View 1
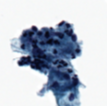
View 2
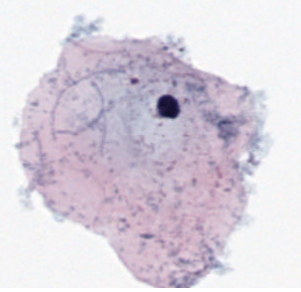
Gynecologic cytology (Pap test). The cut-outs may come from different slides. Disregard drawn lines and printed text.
View 1: polymorphonuclear neutrophil(s)
View 2: superficial squamous cell(s)